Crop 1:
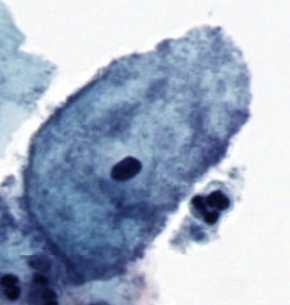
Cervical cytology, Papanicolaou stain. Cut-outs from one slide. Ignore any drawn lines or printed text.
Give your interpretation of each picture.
Gardnerella vaginalis (shift in flora suggestive of bacterial vaginosis).
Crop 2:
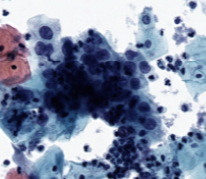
Seen here: atypical squamous cells, cannot exclude HSIL (ASC-H) (category: epithelial cell abnormality, squamous).
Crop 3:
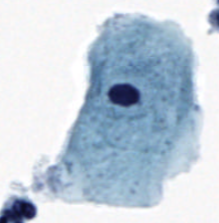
Intermediate squamous cell(s). Category: normal cellular component.
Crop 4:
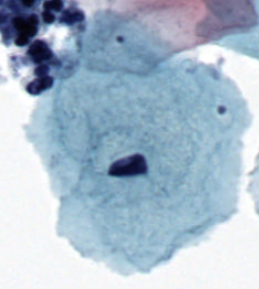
Read as intermediate squamous cell(s).
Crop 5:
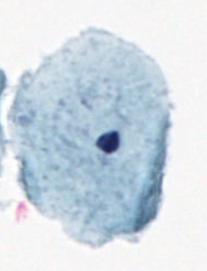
The finding here is intermediate squamous cell(s).
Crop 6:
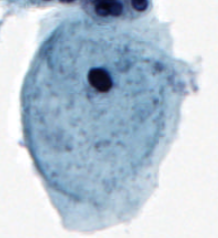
Seen here: intermediate squamous cell(s) (category: normal cellular component).